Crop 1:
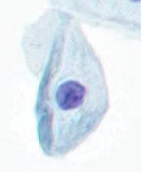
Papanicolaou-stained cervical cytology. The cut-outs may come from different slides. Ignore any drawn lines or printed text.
Intermediate squamous cell(s). Category: normal cellular component.
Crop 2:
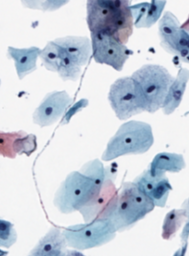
Candida spp. Category: organism.
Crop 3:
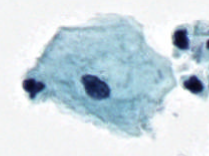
Seen here: intermediate squamous cell(s) (category: normal cellular component).